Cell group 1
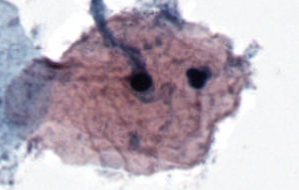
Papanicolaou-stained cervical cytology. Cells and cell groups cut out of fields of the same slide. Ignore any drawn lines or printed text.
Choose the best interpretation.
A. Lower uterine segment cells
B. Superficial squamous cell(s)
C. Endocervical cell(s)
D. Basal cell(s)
B. Superficial squamous cell(s)
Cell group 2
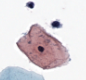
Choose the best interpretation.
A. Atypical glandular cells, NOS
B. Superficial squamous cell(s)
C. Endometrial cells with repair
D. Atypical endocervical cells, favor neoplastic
B. Superficial squamous cell(s)
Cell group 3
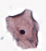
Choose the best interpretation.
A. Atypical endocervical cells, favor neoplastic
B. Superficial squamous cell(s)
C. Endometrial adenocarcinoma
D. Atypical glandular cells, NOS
B. Superficial squamous cell(s)